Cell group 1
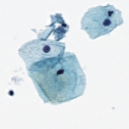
Papanicolaou-stained cervical cytology.
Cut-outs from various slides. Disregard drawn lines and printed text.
Read as intermediate squamous cell(s).
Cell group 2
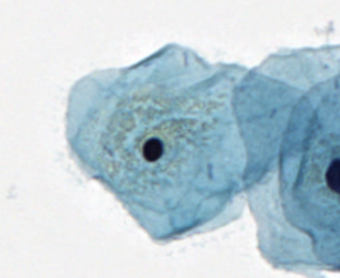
Seen here: superficial squamous cell(s) (category: normal cellular component).